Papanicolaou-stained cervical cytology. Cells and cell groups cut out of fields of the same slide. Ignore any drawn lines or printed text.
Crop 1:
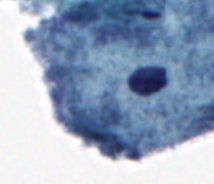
This shows superficial squamous cell(s).
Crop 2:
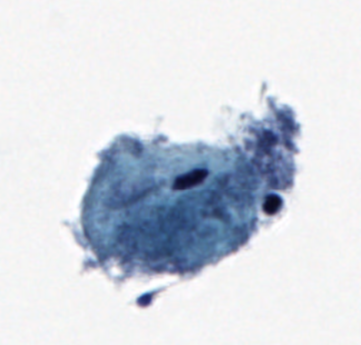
Interpretation: Gardnerella vaginalis.
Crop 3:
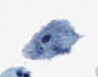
This shows Gardnerella vaginalis.
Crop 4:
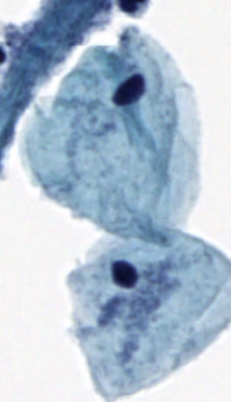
This shows superficial squamous cell(s).
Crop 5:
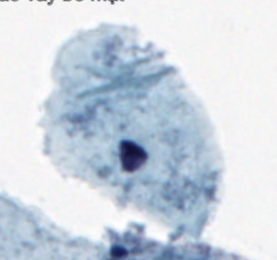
Intermediate squamous cell(s).
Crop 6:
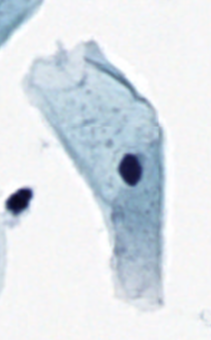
This shows superficial squamous cell(s).